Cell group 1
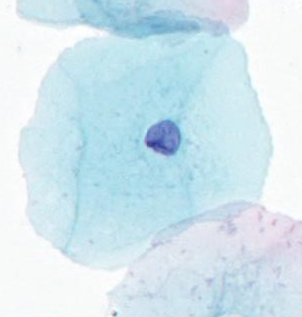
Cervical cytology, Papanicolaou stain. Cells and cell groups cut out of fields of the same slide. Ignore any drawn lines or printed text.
Finding: intermediate squamous cell(s)
Category: normal cellular component
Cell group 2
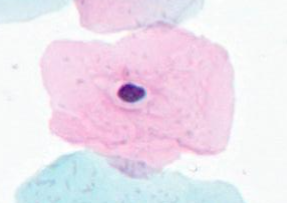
Finding: superficial squamous cell(s)
Category: normal cellular component
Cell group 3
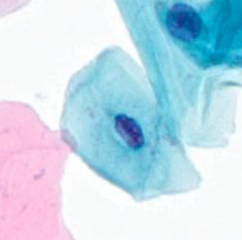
Finding: intermediate squamous cell(s)
Category: normal cellular component
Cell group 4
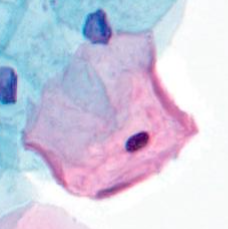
Finding: superficial squamous cell(s)
Category: normal cellular component
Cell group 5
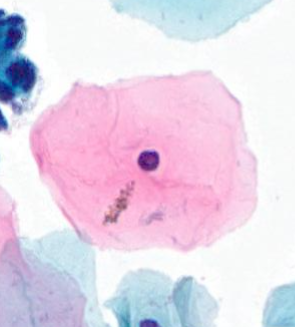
Finding: superficial squamous cell(s)
Category: normal cellular component
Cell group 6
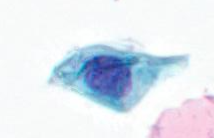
Finding: ASC-US
Category: epithelial cell abnormality, squamous
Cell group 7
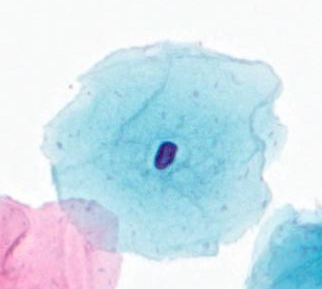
Finding: superficial squamous cell(s)
Category: normal cellular component
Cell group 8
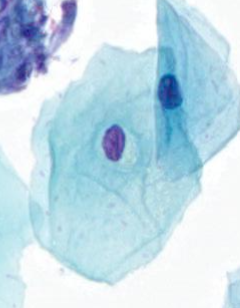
Finding: intermediate squamous cell(s)
Category: normal cellular component